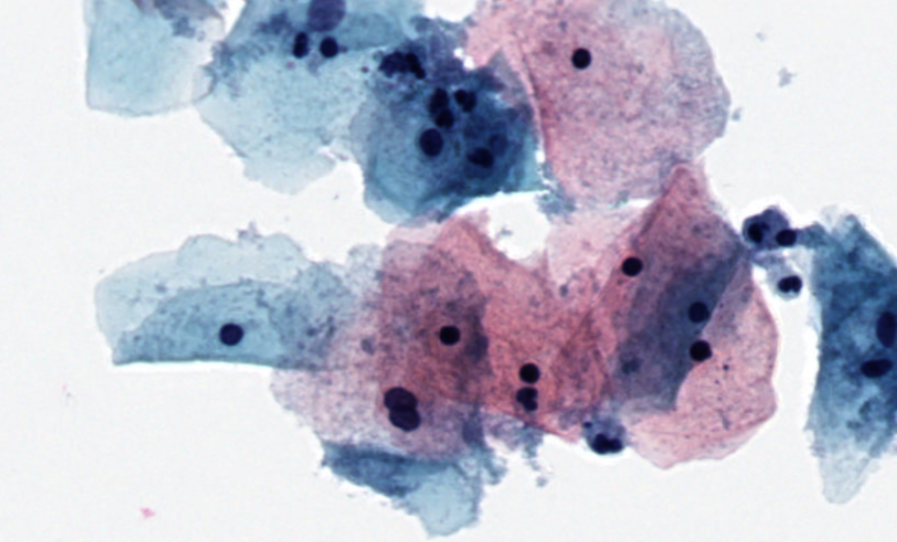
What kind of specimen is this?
Cervical Pap test under the microscope.
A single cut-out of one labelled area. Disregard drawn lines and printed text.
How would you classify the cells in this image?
Read as shift in flora suggestive of bacterial vaginosis.